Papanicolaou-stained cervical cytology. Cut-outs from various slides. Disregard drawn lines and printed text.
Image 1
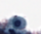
Read as basal cell(s).
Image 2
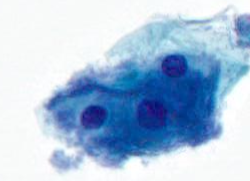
Seen here: Gardnerella vaginalis (category: organism).
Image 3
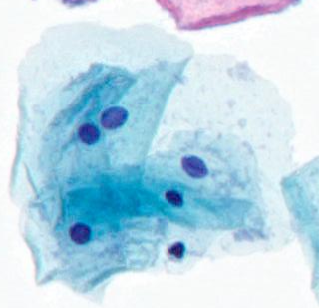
Intermediate squamous cell(s).
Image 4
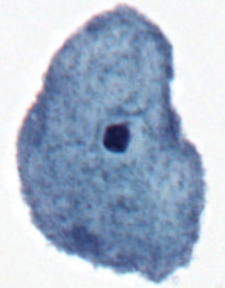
Gardnerella vaginalis. Category: organism.
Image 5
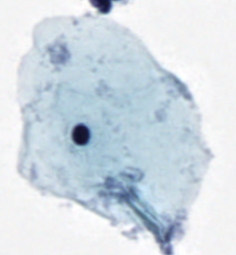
This shows superficial squamous cell(s).